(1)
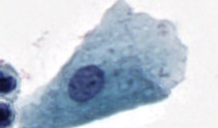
Gynecologic cytology (Pap test).
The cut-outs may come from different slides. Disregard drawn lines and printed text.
The finding here is intermediate squamous cell(s).
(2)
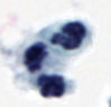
Read as polymorphonuclear neutrophil(s).
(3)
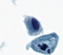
Squamous metaplasia. Category: non-neoplastic finding.
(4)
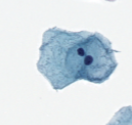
Read as intermediate squamous cell(s).
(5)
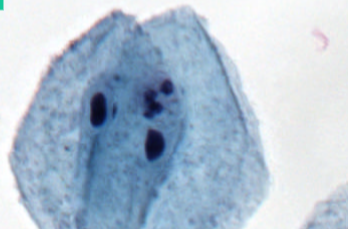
Superficial squamous cell(s). Category: normal cellular component.